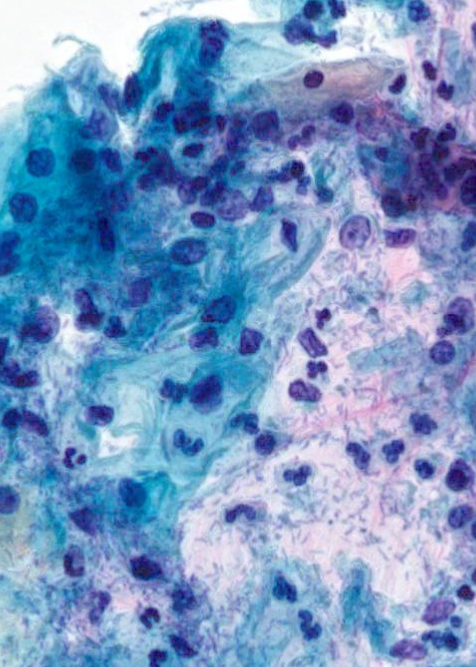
Papanicolaou-stained cervical cytology.
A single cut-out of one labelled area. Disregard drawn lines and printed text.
Finding: intermediate squamous cell(s)
Category: normal cellular component